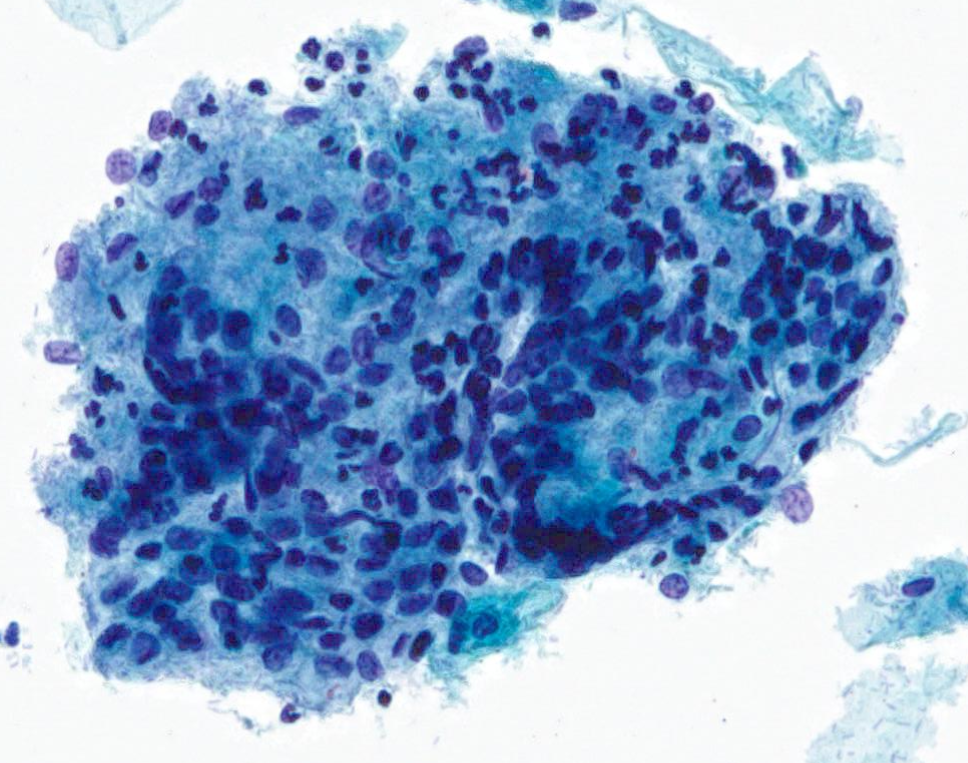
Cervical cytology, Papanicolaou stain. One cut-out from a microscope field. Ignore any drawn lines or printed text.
Finding: endocervical glandular cell(s)
Category: normal cellular component